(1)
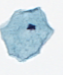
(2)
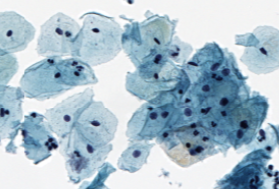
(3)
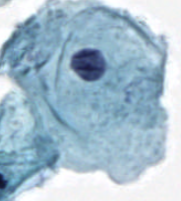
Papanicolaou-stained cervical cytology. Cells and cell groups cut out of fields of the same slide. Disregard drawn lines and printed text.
{"image_1": "intermediate squamous cell(s)", "image_2": "intermediate squamous cell(s)", "image_3": "intermediate squamous cell(s)"}